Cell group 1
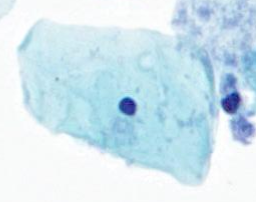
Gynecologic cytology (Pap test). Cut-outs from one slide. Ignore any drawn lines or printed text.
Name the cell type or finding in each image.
Intermediate squamous cell(s). Category: normal cellular component.
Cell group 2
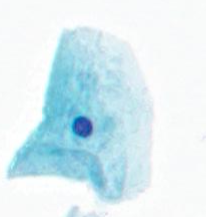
The finding here is intermediate squamous cell(s).
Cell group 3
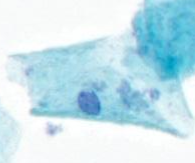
Interpretation: intermediate squamous cell(s).
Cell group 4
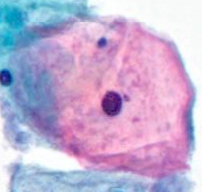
Seen here: superficial squamous cell(s) (category: normal cellular component).
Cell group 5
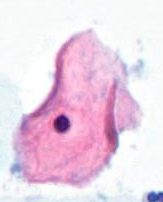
Superficial squamous cell(s). Category: normal cellular component.
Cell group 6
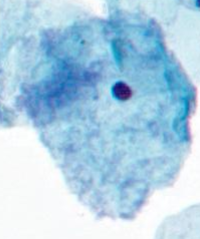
Shift in flora suggestive of bacterial vaginosis. Category: organism.